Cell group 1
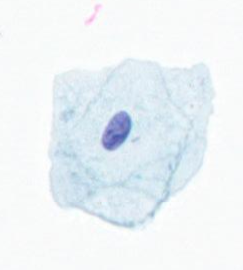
Papanicolaou-stained cervical cytology.
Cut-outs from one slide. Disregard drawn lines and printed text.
This shows intermediate squamous cell(s).
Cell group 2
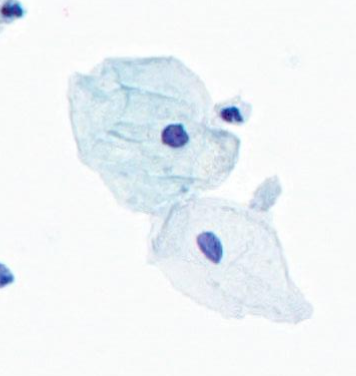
This shows intermediate squamous cell(s).